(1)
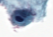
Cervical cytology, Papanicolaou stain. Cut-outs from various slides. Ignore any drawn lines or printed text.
Finding: squamous metaplasia
Category: non-neoplastic finding
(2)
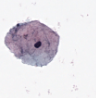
Finding: superficial squamous cell(s)
Category: normal cellular component
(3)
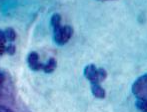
Finding: polymorphonuclear neutrophil(s)
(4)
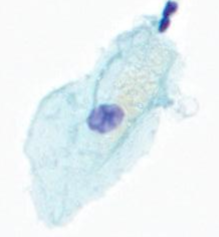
Finding: intermediate squamous cell(s)
Category: normal cellular component